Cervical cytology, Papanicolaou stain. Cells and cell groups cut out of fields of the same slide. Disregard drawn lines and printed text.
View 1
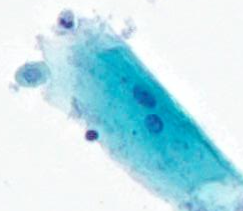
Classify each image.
Seen here: superficial squamous cell(s) (category: normal cellular component).
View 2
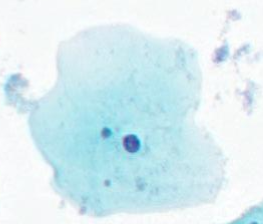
The finding here is superficial squamous cell(s).
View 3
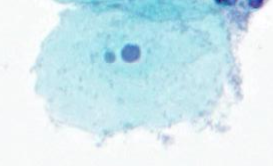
Read as superficial squamous cell(s).
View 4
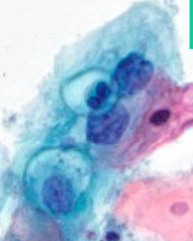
Interpretation: ASC-US.
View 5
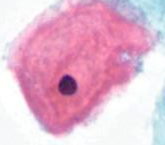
Superficial squamous cell(s).
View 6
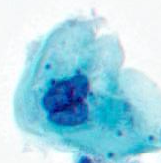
The finding here is LSIL.
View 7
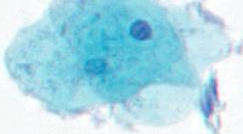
Interpretation: intermediate squamous cell(s).
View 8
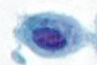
Seen here: ASC-US (category: epithelial cell abnormality, squamous).